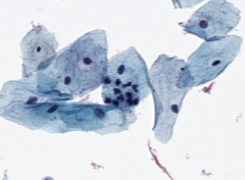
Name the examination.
Papanicolaou-stained cervical cytology.
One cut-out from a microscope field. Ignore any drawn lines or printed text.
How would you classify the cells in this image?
Read as intermediate squamous cell(s).